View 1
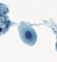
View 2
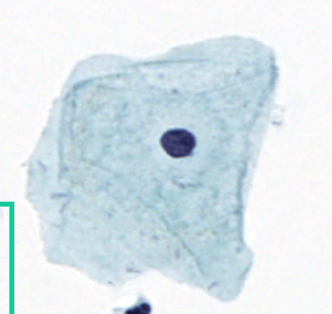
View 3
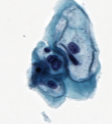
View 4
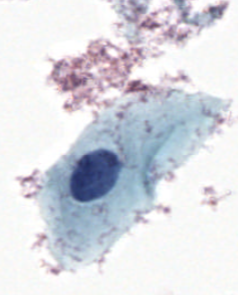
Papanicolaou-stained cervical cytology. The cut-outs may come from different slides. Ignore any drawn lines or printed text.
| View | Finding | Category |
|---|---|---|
| 1 | parabasal cell(s) | normal cellular component |
| 2 | intermediate squamous cell(s) | normal cellular component |
| 3 | low-grade squamous intraepithelial lesion (LSIL) | epithelial cell abnormality, squamous |
| 4 | intermediate squamous cell(s) | normal cellular component |